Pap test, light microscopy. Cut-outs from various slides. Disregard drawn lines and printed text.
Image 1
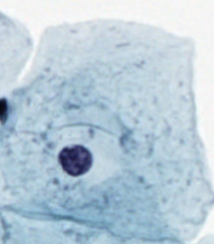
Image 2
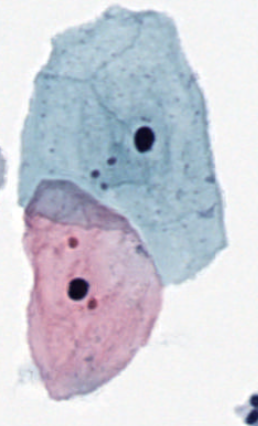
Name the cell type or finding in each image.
Image 1: intermediate squamous cell(s)
Image 2: superficial squamous cell(s)